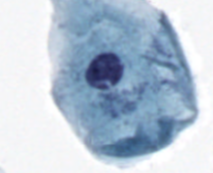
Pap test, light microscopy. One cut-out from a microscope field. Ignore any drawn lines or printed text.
This shows intermediate squamous cell(s).